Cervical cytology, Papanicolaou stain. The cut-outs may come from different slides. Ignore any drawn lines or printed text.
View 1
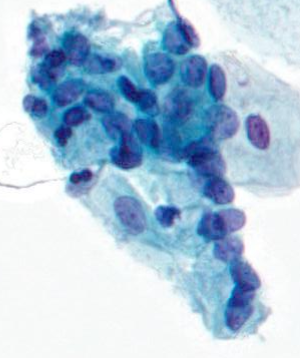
Endocervical cell(s).
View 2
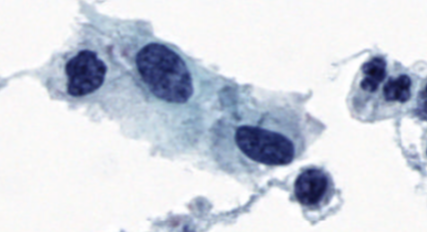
The finding here is atypical squamous cells, cannot exclude HSIL (ASC-H).
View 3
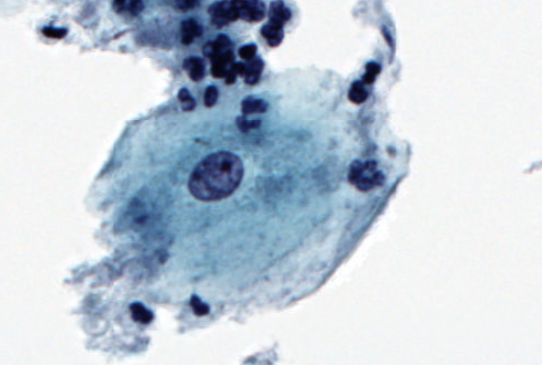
Shift in flora suggestive of bacterial vaginosis.
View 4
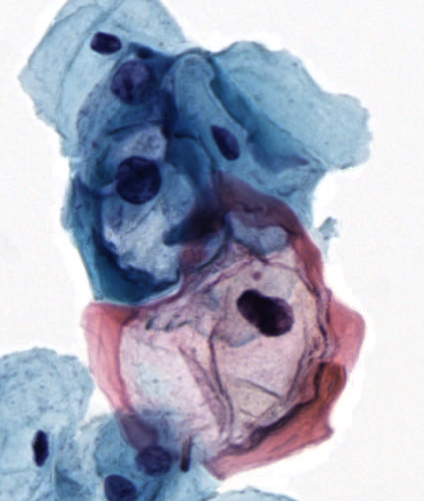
Read as low-grade squamous intraepithelial lesion (LSIL).
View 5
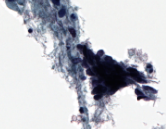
HSIL.
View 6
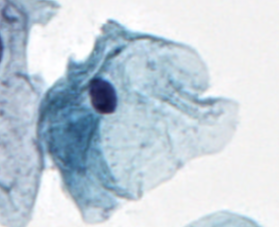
Intermediate squamous cell(s).